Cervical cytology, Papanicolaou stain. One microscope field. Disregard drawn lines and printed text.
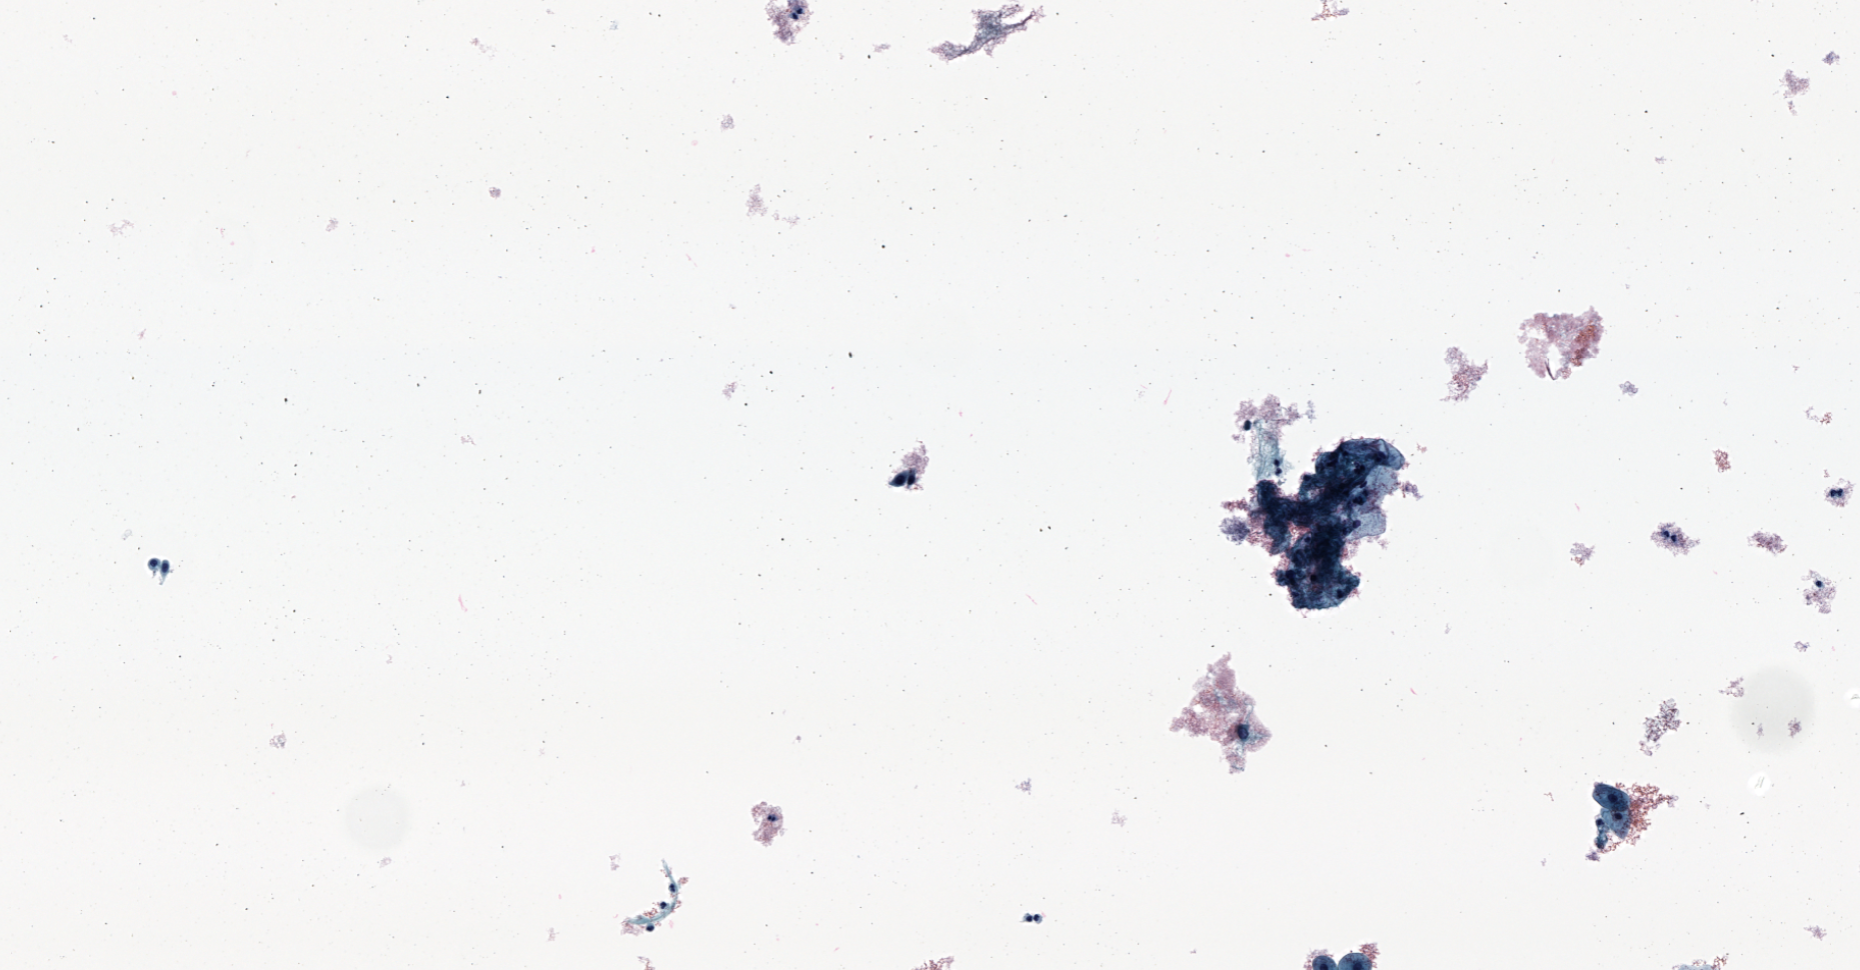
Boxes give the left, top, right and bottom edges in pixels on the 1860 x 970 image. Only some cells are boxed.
1. Squamous metaplasia: left=1550, top=750, right=1673, bottom=864